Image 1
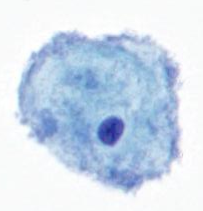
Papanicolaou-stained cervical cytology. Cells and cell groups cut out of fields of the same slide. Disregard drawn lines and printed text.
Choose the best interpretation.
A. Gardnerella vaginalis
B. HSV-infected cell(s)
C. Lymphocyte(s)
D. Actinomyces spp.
A. Gardnerella vaginalis
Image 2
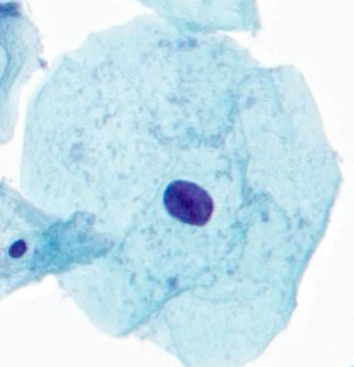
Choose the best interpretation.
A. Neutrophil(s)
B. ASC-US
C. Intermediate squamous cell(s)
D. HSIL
C. Intermediate squamous cell(s)
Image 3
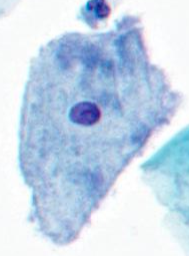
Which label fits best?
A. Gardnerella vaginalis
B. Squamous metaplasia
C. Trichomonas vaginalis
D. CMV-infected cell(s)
A. Gardnerella vaginalis